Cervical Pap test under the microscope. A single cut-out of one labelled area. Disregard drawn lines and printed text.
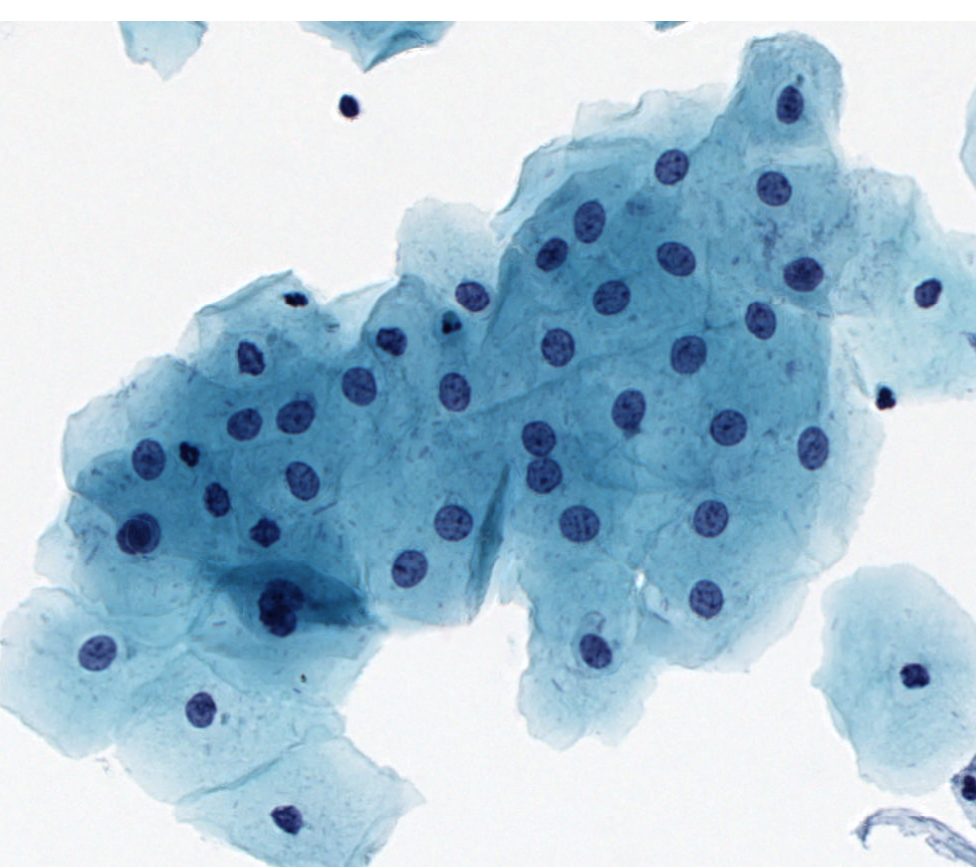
Interpretation: intermediate squamous cell(s).